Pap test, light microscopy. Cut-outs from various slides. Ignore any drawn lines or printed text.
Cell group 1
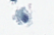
Finding: Trichomonas vaginalis
Category: organism
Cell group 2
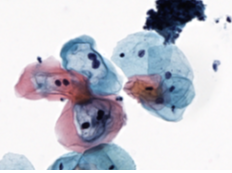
Finding: low-grade squamous intraepithelial lesion (LSIL)
Category: epithelial cell abnormality, squamous
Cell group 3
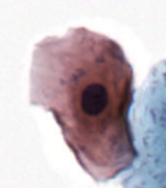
Finding: ASC-US
Category: epithelial cell abnormality, squamous
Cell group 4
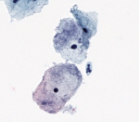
Finding: shift in flora suggestive of bacterial vaginosis
Category: organism